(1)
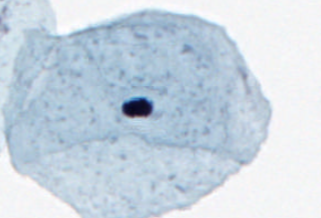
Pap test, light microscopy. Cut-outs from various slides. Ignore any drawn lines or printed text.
Superficial squamous cell(s).
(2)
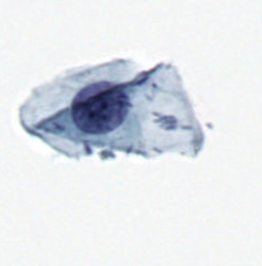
Read as ASC-US.